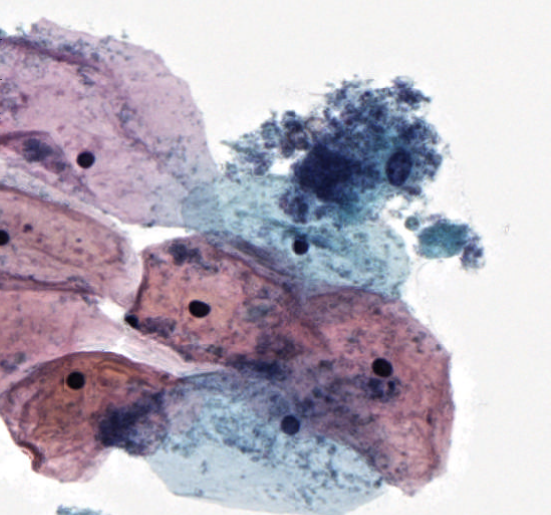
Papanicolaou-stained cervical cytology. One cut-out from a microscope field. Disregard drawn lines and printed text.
This shows superficial squamous cell(s).